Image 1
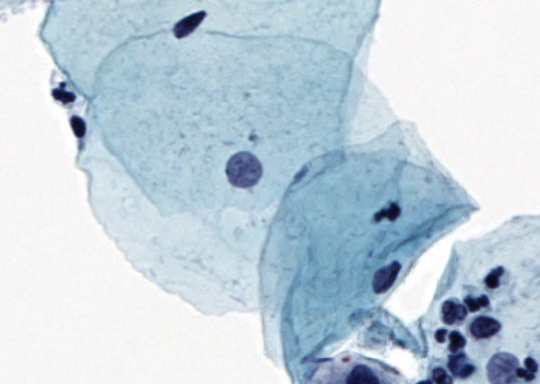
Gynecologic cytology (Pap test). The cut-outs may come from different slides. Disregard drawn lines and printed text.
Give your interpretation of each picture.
Read as intermediate squamous cell(s).
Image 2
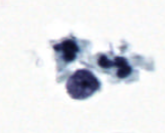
This shows neutrophil(s).
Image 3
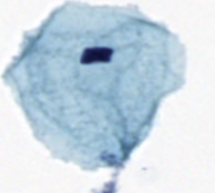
The finding here is superficial squamous cell(s).
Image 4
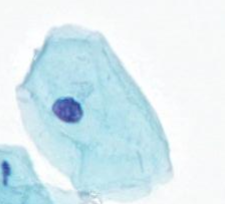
Intermediate squamous cell(s). Category: normal cellular component.